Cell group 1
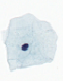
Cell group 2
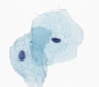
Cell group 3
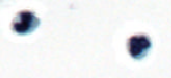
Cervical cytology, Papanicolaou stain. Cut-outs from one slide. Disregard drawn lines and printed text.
{"cell_group_1": "intermediate squamous cell(s)", "cell_group_2": "intermediate squamous cell(s)", "cell_group_3": "neutrophil(s)"}